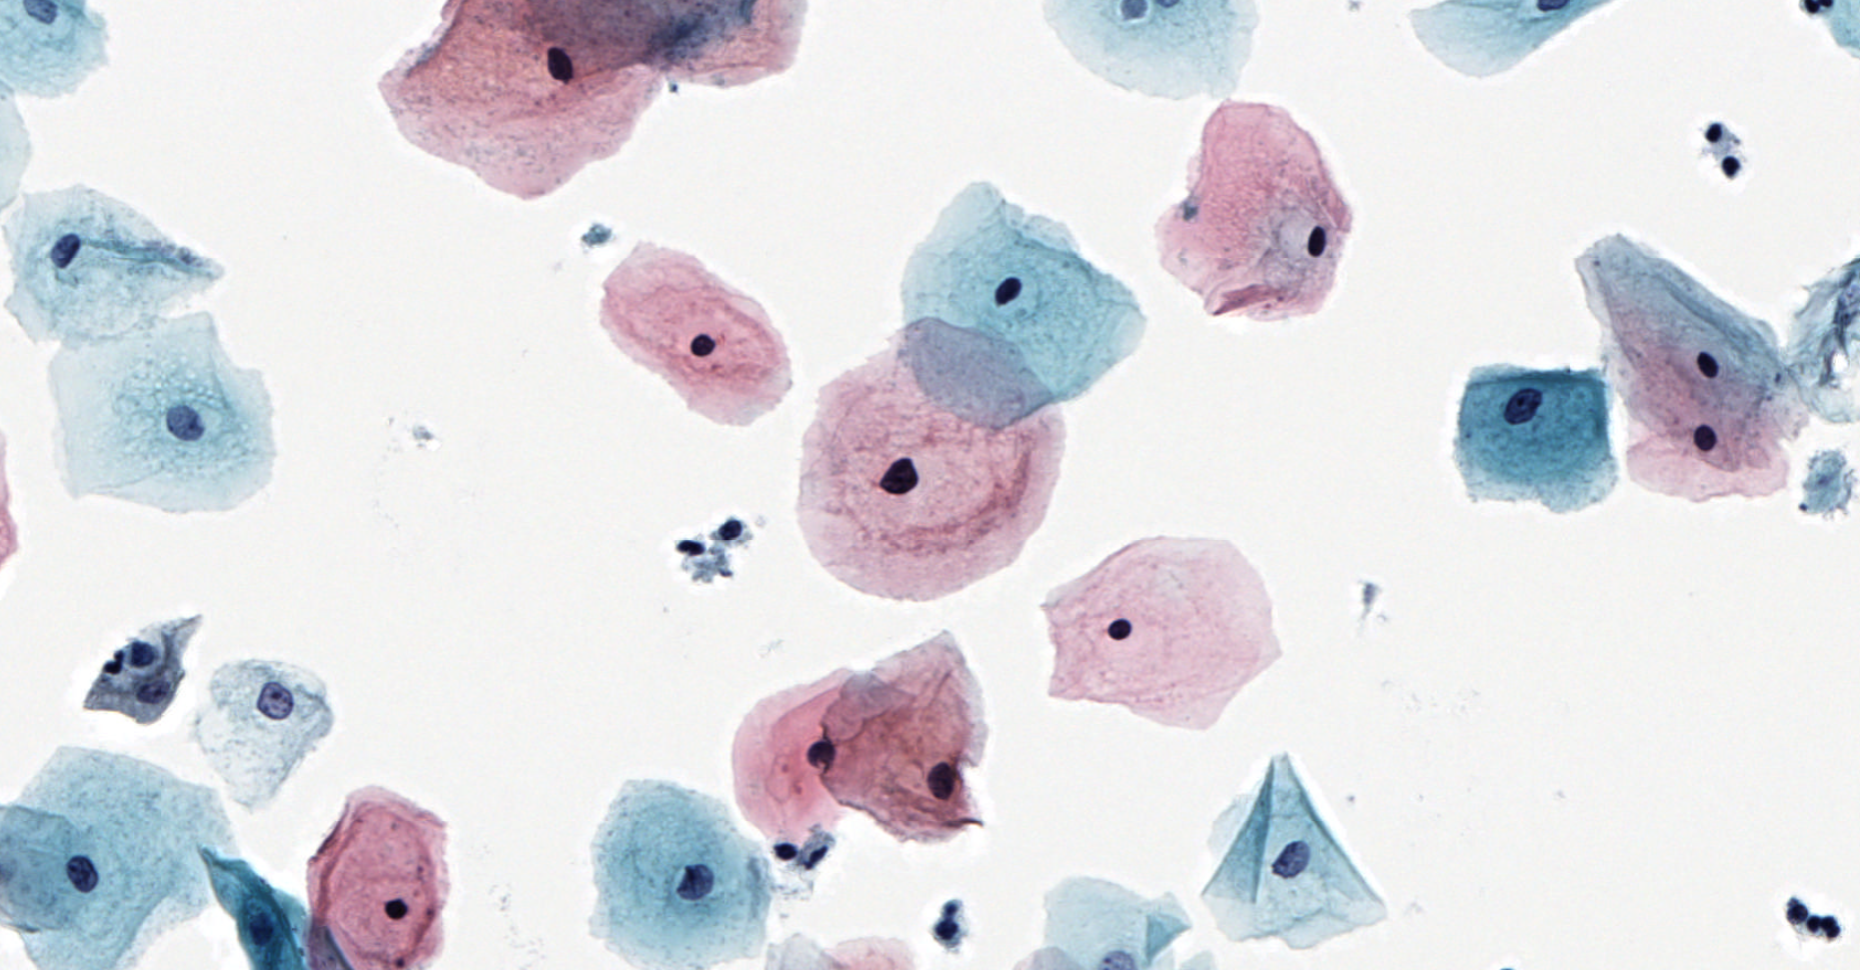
Gynecologic cytology (Pap test).
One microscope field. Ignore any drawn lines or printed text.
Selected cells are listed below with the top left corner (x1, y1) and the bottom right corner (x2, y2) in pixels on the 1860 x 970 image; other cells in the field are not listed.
Superficial squamous cell(s) at x1=747, y1=212, x2=1181, y2=620